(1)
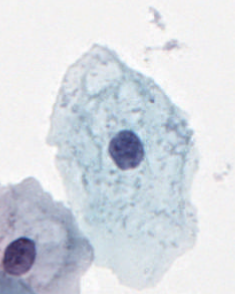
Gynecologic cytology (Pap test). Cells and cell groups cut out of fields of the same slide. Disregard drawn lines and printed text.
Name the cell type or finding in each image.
Interpretation: intermediate squamous cell(s).
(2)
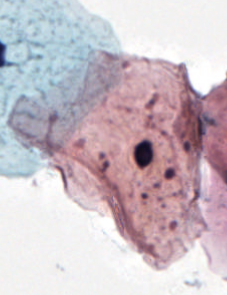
Superficial squamous cell(s).